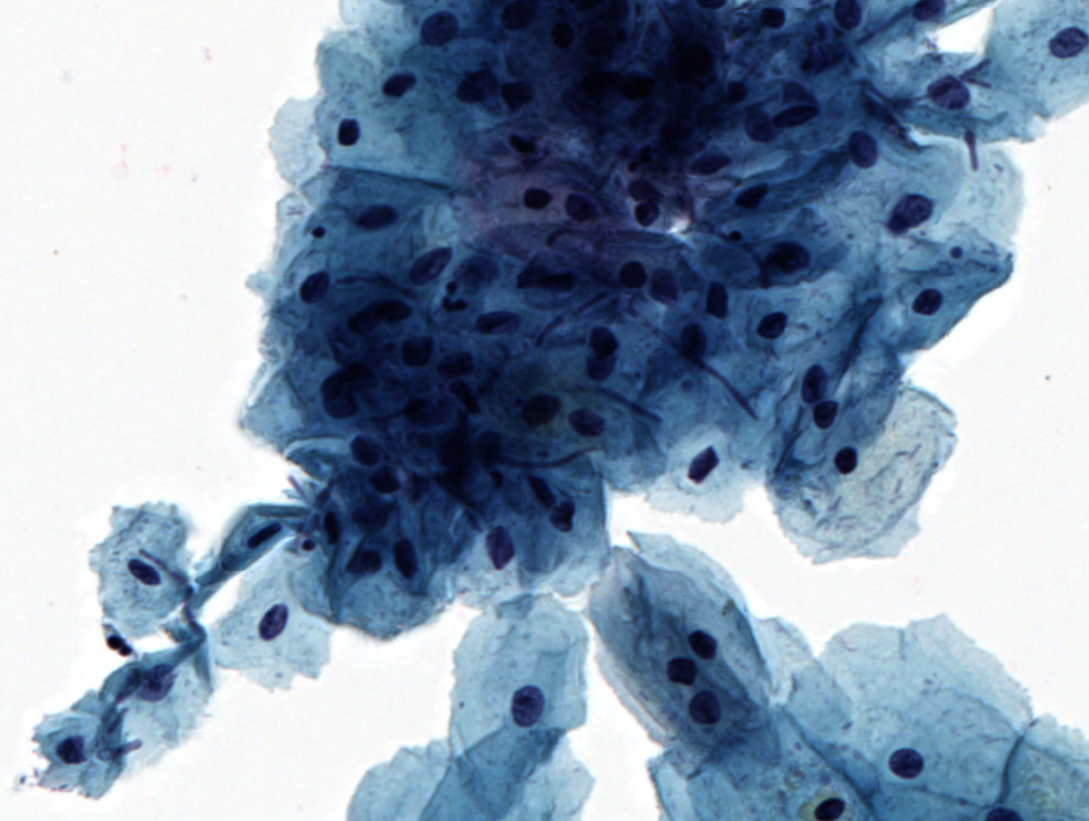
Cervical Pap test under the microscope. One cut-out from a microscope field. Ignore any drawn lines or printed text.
Interpretation: fungal organisms morphologically consistent with Candida spp.